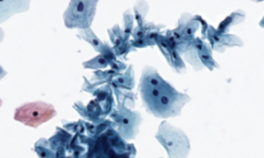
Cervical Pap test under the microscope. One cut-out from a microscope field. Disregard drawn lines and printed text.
Fungal organisms morphologically consistent with Candida spp. Category: organism.